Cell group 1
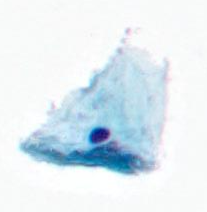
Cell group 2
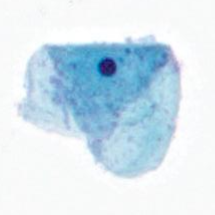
Cervical Pap test under the microscope.
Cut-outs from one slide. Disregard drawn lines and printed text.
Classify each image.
Cell group 1: superficial squamous cell(s)
Cell group 2: superficial squamous cell(s)